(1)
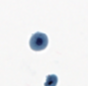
Gynecologic cytology (Pap test).
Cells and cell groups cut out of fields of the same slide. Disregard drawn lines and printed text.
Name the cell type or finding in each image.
Read as squamous metaplasia.
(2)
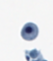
Interpretation: squamous metaplasia.
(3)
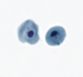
The finding here is squamous metaplasia.
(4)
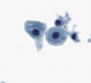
Squamous metaplasia. Category: non-neoplastic finding.
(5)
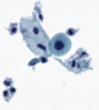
Squamous metaplasia.
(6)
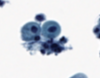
Squamous metaplasia.